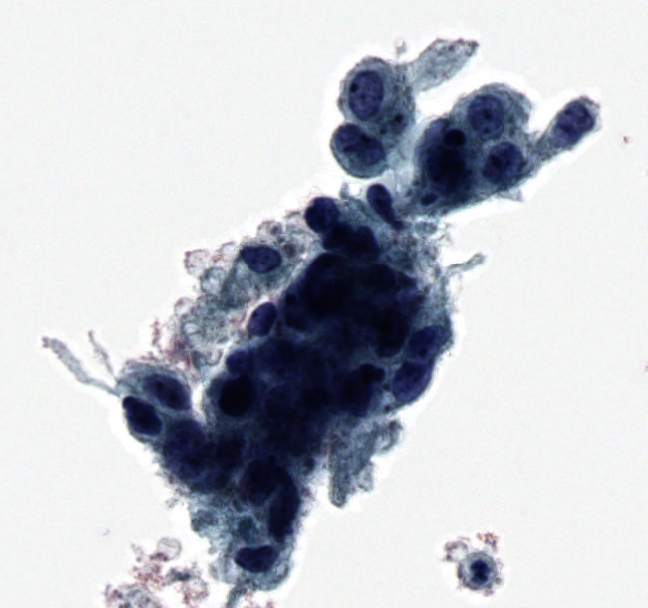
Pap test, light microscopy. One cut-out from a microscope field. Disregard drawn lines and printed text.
Finding: HSIL
Category: epithelial cell abnormality, squamous